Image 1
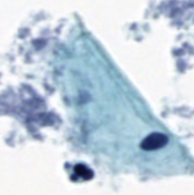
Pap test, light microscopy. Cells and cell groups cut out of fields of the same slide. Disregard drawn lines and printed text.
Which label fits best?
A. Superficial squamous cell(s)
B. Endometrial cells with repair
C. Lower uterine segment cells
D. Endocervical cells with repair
A. Superficial squamous cell(s)
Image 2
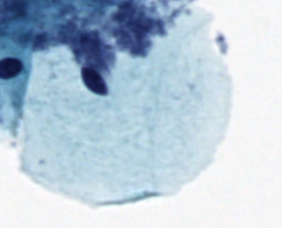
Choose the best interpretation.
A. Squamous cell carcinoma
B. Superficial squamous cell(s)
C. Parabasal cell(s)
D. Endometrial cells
B. Superficial squamous cell(s)